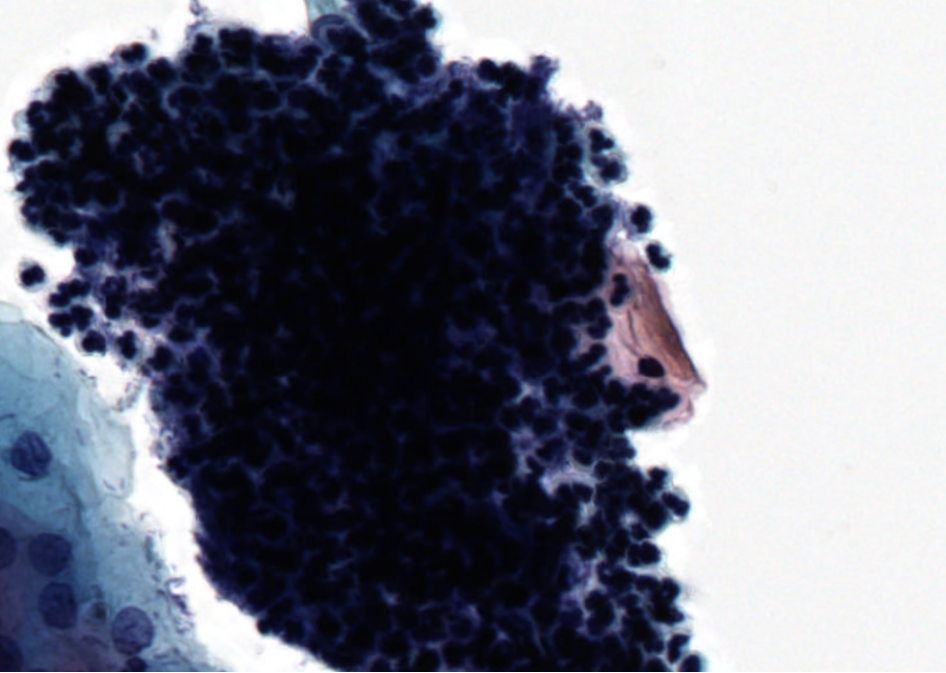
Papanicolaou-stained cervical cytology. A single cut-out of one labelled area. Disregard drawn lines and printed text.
The finding here is neutrophil(s).